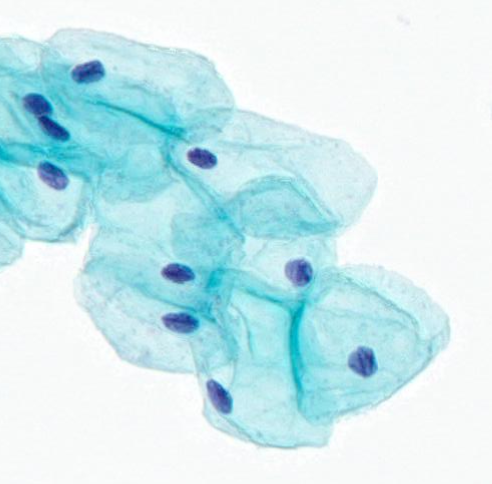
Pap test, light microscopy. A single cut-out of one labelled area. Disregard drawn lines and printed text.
Interpretation: intermediate squamous cell(s).